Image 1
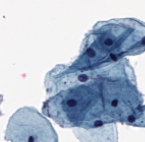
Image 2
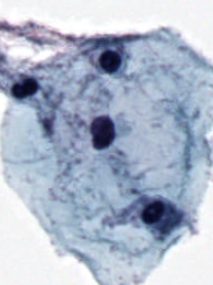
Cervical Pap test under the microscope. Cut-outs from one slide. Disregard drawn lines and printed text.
{"image_1": "intermediate squamous cell(s)", "image_2": "intermediate squamous cell(s)"}